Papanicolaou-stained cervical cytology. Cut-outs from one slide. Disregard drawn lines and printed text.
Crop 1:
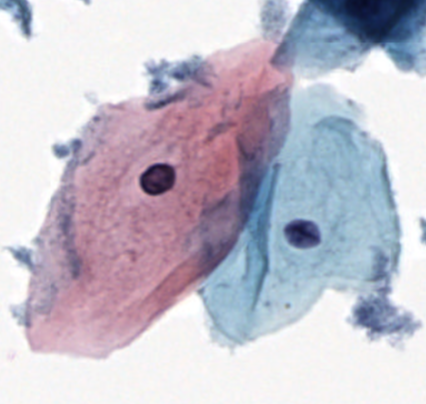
{"finding": "superficial squamous cell(s)", "category": "normal cellular component"}
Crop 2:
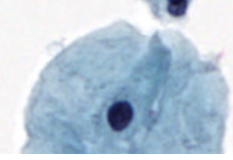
{"finding": "superficial squamous cell(s)", "category": "normal cellular component"}